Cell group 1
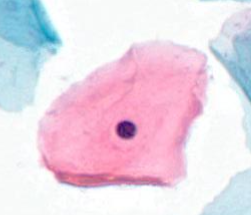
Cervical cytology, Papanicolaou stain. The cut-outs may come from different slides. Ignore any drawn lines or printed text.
This shows superficial squamous cell(s).
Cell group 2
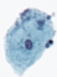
This shows intermediate squamous cell(s).
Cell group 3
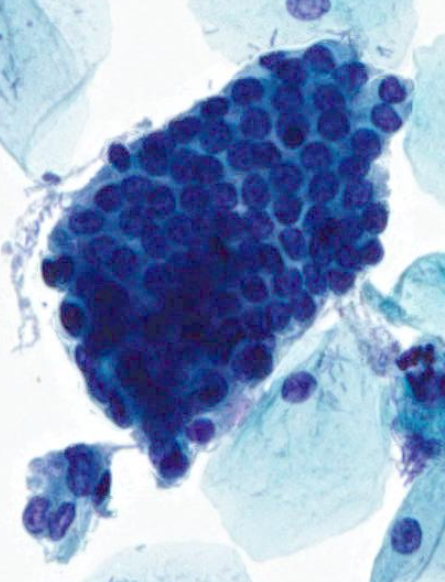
The finding here is endocervical cell(s).